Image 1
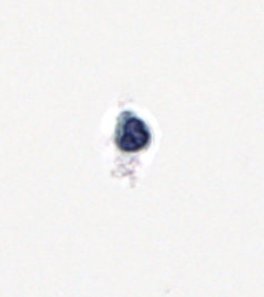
Papanicolaou-stained cervical cytology.
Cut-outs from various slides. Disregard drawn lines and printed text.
Finding: polymorphonuclear neutrophil(s)
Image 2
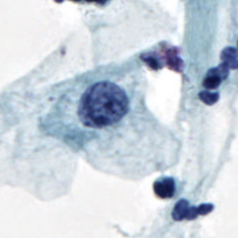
Finding: squamous metaplasia
Category: non-neoplastic finding
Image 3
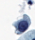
Finding: low-grade squamous intraepithelial lesion (LSIL)
Category: epithelial cell abnormality, squamous
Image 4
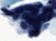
Finding: atypical glandular cells, favor neoplastic (AGC-FN)
Category: epithelial cell abnormality, glandular
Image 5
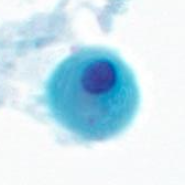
Finding: squamous metaplasia
Category: non-neoplastic finding